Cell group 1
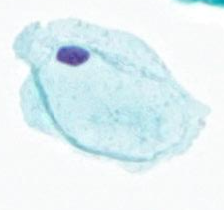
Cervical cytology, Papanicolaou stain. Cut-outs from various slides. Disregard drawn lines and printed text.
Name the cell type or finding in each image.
This shows superficial squamous cell(s).
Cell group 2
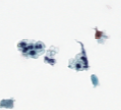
Interpretation: neutrophil(s).
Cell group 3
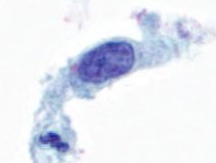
High-grade squamous intraepithelial lesion (HSIL).